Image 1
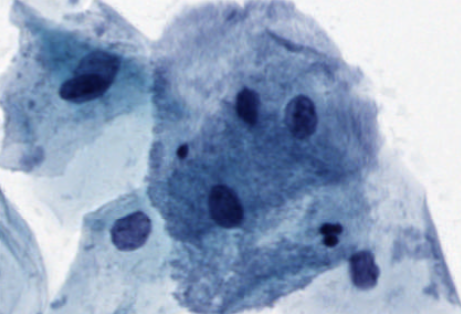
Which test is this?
Pap test, light microscopy.
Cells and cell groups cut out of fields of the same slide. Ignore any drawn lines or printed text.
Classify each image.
Interpretation: Gardnerella vaginalis (shift in flora suggestive of bacterial vaginosis).
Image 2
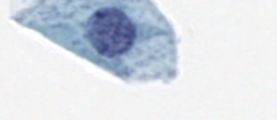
Intermediate squamous cell(s).
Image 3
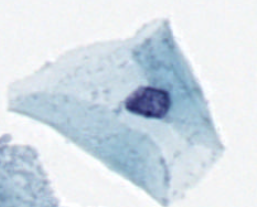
This shows intermediate squamous cell(s).
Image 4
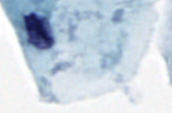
The finding here is intermediate squamous cell(s).
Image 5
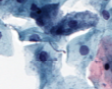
The finding here is Candida spp.